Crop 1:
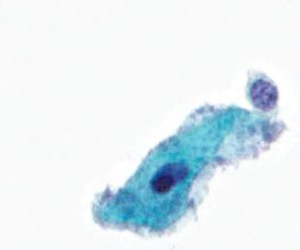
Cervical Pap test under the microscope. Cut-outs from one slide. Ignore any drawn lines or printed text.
Gardnerella vaginalis (shift in flora suggestive of bacterial vaginosis). Category: organism.
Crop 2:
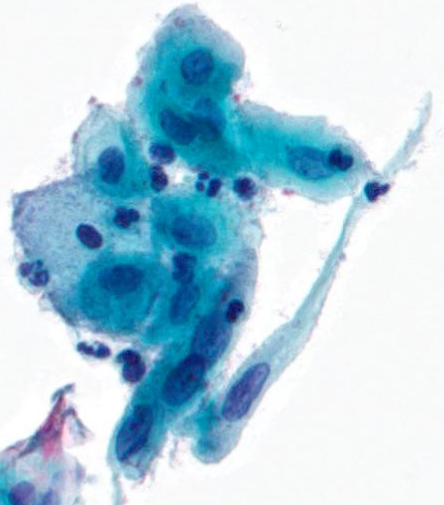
This shows low-grade squamous intraepithelial lesion (LSIL).
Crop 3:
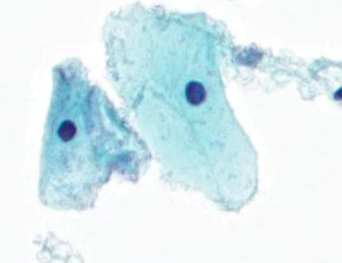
Intermediate squamous cell(s).
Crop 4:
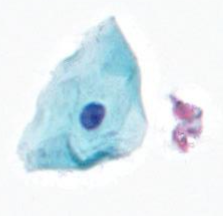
This shows intermediate squamous cell(s).
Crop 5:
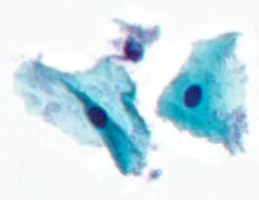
Seen here: Gardnerella vaginalis (shift in flora suggestive of bacterial vaginosis) (category: organism).
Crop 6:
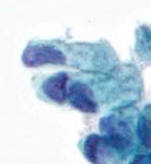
Endocervical cell(s).
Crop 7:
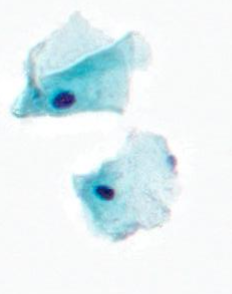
Superficial squamous cell(s).
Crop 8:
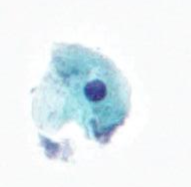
Seen here: intermediate squamous cell(s) (category: normal cellular component).